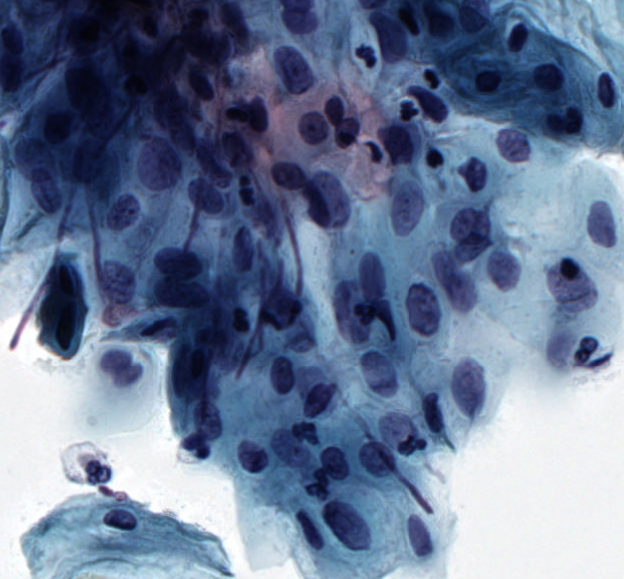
Cervical Pap test under the microscope.
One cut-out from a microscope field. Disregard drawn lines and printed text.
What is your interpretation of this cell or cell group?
Seen here: fungal organisms morphologically consistent with Candida spp. (category: organism).